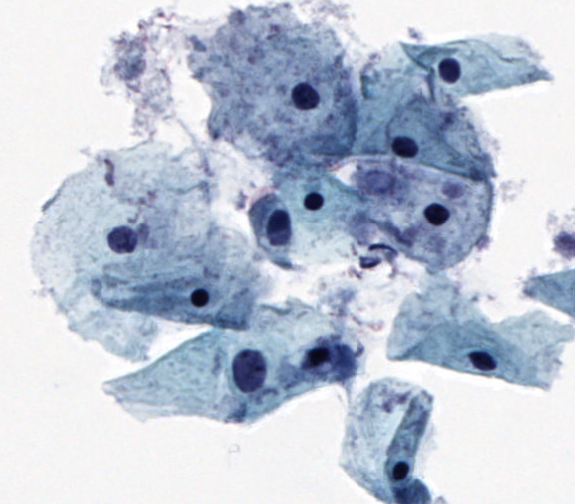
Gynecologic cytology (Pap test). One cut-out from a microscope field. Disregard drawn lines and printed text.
Shift in flora suggestive of bacterial vaginosis.